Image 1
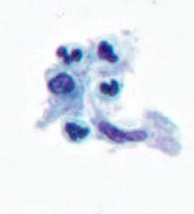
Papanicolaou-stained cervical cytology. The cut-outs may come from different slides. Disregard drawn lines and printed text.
The finding here is neutrophil(s).
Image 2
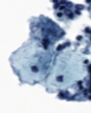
Superficial squamous cell(s).